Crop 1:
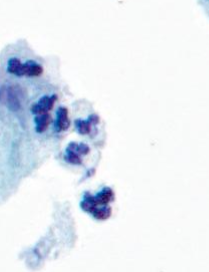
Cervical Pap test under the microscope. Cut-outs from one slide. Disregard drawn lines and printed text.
Polymorphonuclear neutrophil(s).
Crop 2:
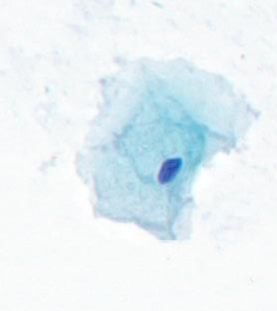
This shows intermediate squamous cell(s).
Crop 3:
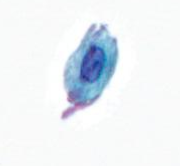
Parabasal cell(s). Category: normal cellular component.